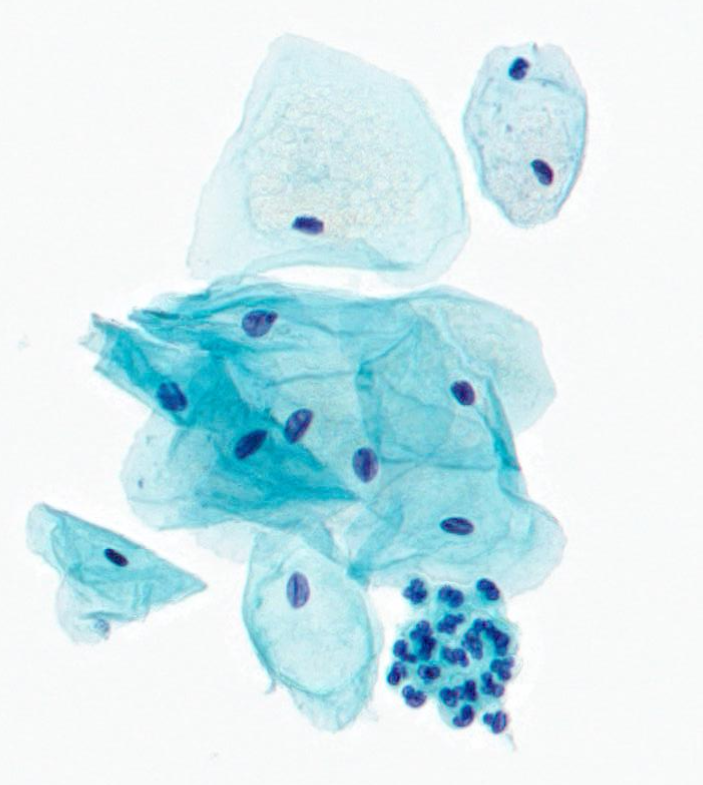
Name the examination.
Cervical cytology, Papanicolaou stain.
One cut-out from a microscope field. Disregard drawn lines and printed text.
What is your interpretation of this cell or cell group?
This shows intermediate squamous cell(s).